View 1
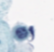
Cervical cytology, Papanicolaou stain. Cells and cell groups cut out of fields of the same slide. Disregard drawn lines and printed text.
Intermediate squamous cell(s). Category: normal cellular component.
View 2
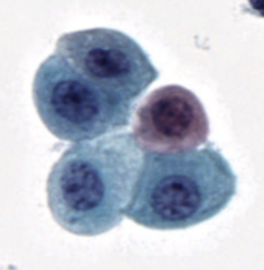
The finding here is squamous metaplasia.
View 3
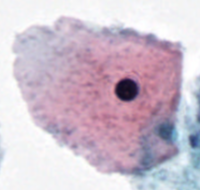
Superficial squamous cell(s). Category: normal cellular component.
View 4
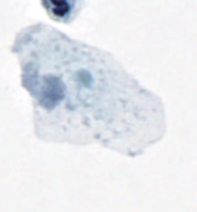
The finding here is superficial squamous cell(s).